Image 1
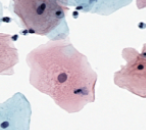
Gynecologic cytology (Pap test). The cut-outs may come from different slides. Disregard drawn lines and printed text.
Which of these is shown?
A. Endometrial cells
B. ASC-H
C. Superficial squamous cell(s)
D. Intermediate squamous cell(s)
C. Superficial squamous cell(s)
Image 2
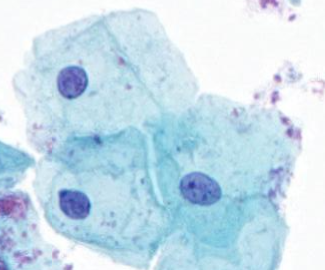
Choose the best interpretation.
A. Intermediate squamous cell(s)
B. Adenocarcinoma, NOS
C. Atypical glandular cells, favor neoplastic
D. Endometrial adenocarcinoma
A. Intermediate squamous cell(s)